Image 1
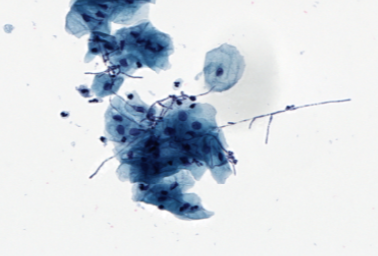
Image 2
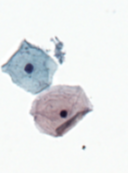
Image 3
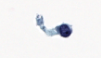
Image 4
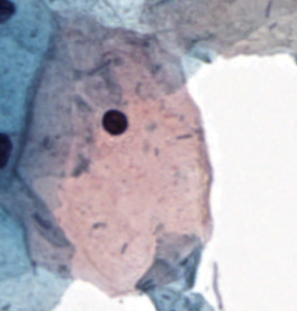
Papanicolaou-stained cervical cytology.
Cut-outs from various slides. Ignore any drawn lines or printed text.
Image 1: fungal organisms morphologically consistent with Candida spp.
Image 2: superficial squamous cell(s)
Image 3: low-grade squamous intraepithelial lesion (LSIL)
Image 4: superficial squamous cell(s)